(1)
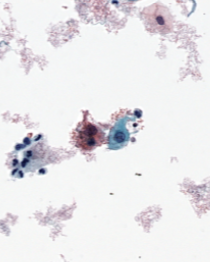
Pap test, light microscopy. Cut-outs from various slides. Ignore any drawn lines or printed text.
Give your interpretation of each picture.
Read as squamous cell carcinoma (SCC).
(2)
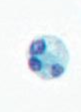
The finding here is neutrophil(s).
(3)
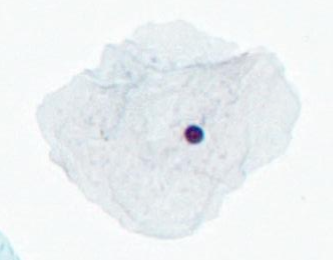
This shows superficial squamous cell(s).
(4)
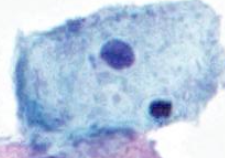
Interpretation: Gardnerella vaginalis.
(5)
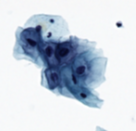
This shows low-grade squamous intraepithelial lesion (LSIL).
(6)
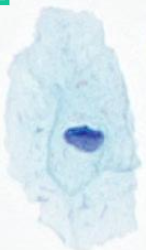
Seen here: superficial squamous cell(s) (category: normal cellular component).
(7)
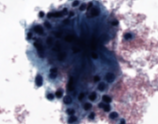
The finding here is Gardnerella vaginalis.
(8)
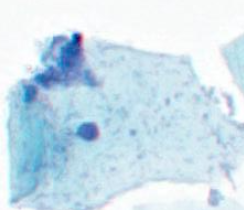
Superficial squamous cell(s). Category: normal cellular component.